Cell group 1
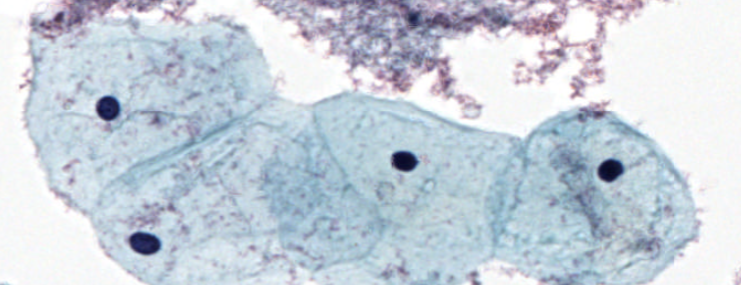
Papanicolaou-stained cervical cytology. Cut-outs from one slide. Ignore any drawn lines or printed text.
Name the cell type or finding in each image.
The finding here is superficial squamous cell(s).
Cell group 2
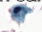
Seen here: squamous metaplasia (category: non-neoplastic finding).
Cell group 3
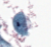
Seen here: squamous metaplasia (category: non-neoplastic finding).
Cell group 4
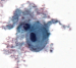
This shows squamous metaplasia.
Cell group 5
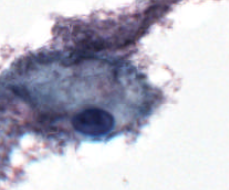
Read as intermediate squamous cell(s).
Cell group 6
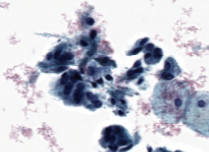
Atypical endocervical cells, favor neoplastic.